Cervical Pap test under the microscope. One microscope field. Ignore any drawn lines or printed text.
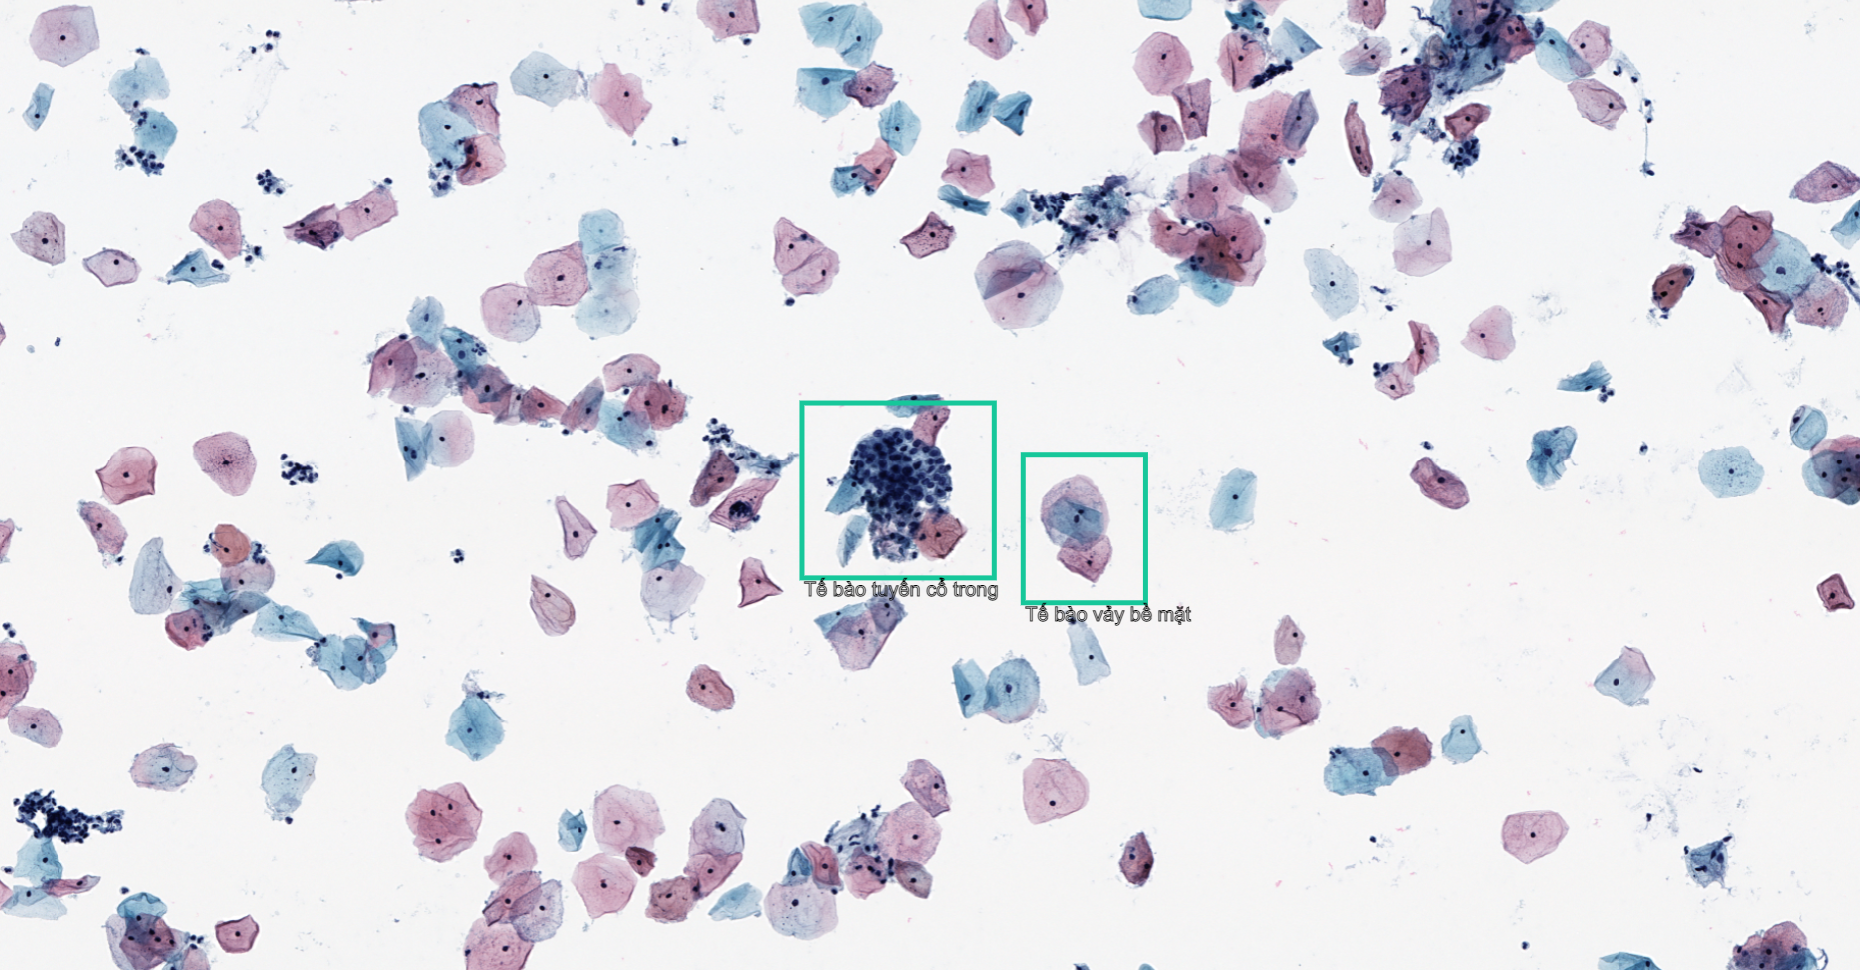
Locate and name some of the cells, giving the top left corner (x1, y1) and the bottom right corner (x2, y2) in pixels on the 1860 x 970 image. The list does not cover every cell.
Neutrophil(s) at x1=247, y1=423, x2=358, y2=534
Neutrophil(s) at x1=253, y1=152, x2=308, y2=211
Superficial squamous cell(s) at x1=264, y1=606, x2=424, y2=713
Superficial squamous cell(s) at x1=393, y1=25, x2=671, y2=213
Superficial squamous cell(s) at x1=430, y1=825, x2=575, y2=970
Superficial squamous cell(s) at x1=518, y1=462, x2=706, y2=672
Neutrophil(s) at x1=690, y1=413, x2=743, y2=457
Endocervical cell(s) at x1=802, y1=403, x2=994, y2=578
Superficial squamous cell(s) at x1=937, y1=1, x2=1078, y2=152
Superficial squamous cell(s) at x1=1023, y1=455, x2=1145, y2=603
Superficial squamous cell(s) at x1=1176, y1=445, x2=1298, y2=582
Superficial squamous cell(s) at x1=1195, y1=613, x2=1346, y2=755
Superficial squamous cell(s) at x1=1318, y1=678, x2=1595, y2=880
Superficial squamous cell(s) at x1=1366, y1=164, x2=1466, y2=284
Superficial squamous cell(s) at x1=1692, y1=379, x2=1860, y2=580